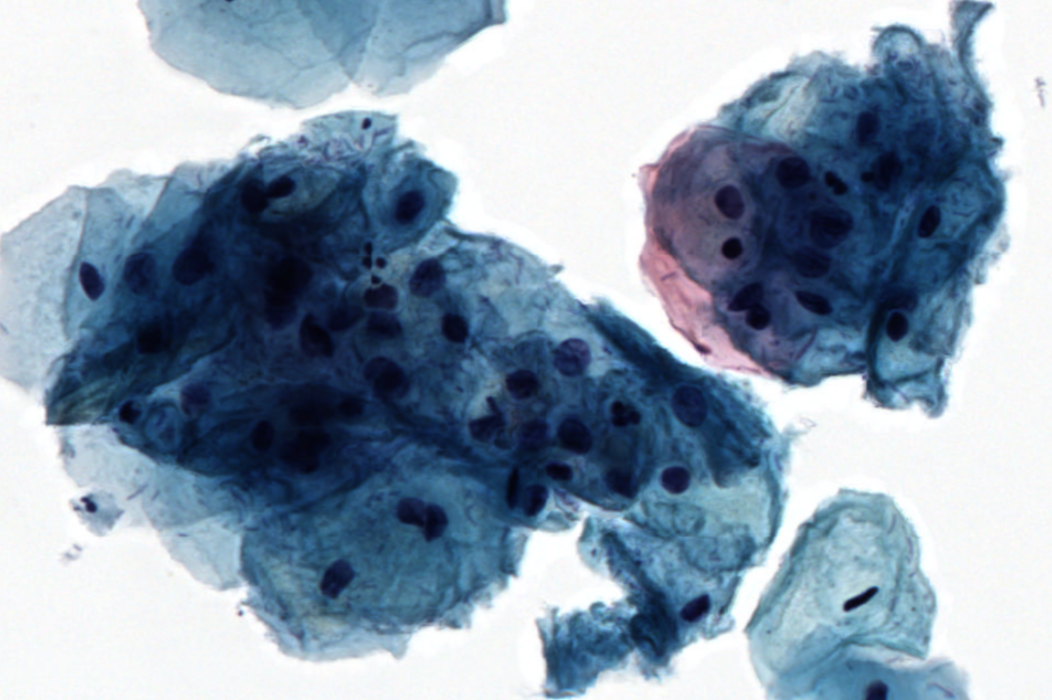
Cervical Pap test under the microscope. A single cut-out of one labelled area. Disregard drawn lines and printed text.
Seen here: intermediate squamous cell(s) (category: normal cellular component).